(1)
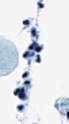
Papanicolaou-stained cervical cytology.
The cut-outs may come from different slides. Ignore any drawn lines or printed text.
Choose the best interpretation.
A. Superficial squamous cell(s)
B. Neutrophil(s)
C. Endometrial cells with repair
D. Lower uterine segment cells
B. Neutrophil(s)
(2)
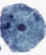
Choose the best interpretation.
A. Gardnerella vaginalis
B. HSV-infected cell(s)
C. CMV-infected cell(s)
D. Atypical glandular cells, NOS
A. Gardnerella vaginalis